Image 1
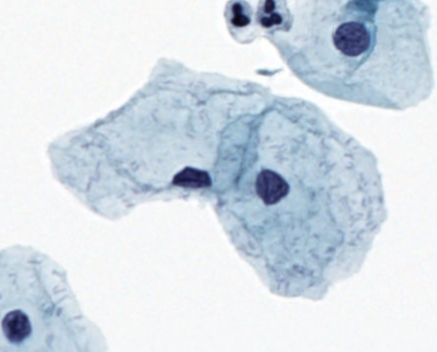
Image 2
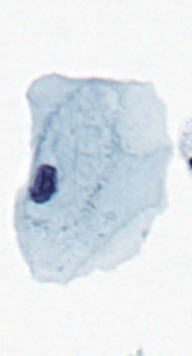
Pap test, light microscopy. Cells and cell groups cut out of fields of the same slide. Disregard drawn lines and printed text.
Image 1: intermediate squamous cell(s)
Image 2: intermediate squamous cell(s)